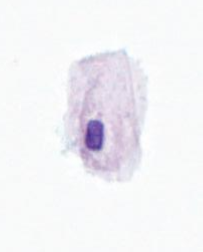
Pap test, light microscopy.
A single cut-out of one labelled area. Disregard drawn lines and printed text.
Superficial squamous cell(s).